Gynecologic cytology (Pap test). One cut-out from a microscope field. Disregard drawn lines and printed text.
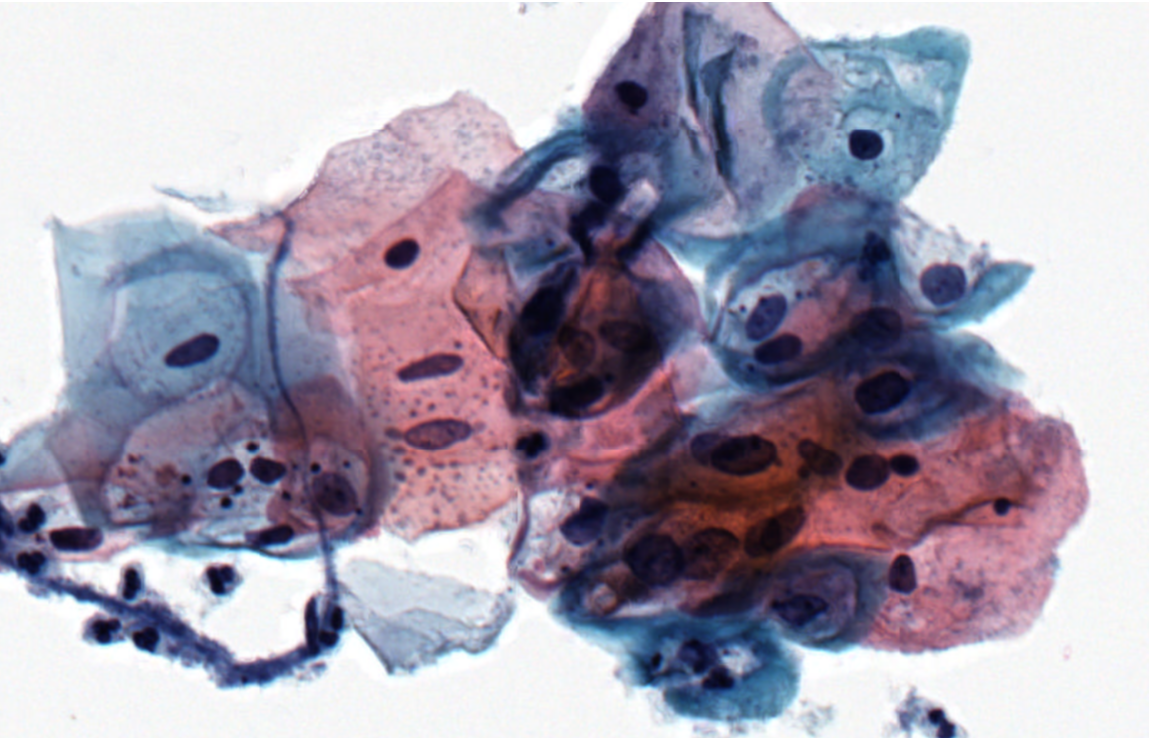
This shows low-grade squamous intraepithelial lesion (LSIL).